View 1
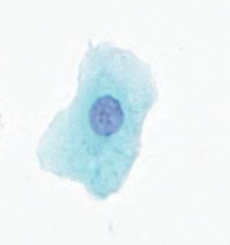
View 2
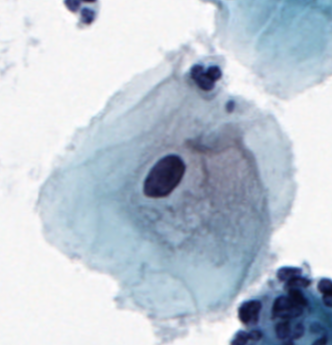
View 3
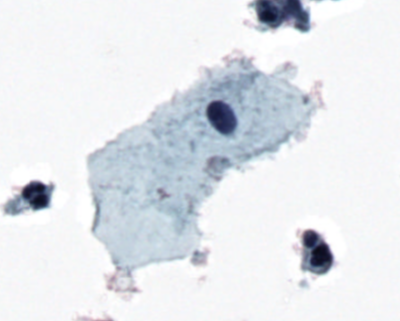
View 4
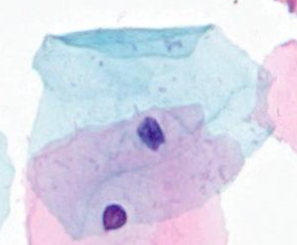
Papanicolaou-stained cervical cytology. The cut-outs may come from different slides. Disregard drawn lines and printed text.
{"view_1": "intermediate squamous cell(s)", "view_2": "intermediate squamous cell(s)", "view_3": "intermediate squamous cell(s)", "view_4": "intermediate squamous cell(s)"}